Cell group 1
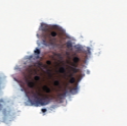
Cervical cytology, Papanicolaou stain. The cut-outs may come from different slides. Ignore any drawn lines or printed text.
The finding here is Gardnerella vaginalis (shift in flora suggestive of bacterial vaginosis).
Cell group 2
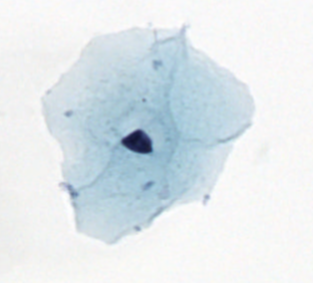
Read as intermediate squamous cell(s).
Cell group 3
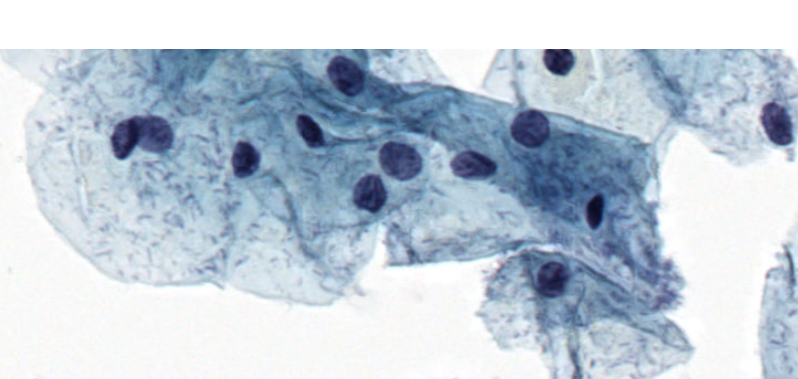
Intermediate squamous cell(s).
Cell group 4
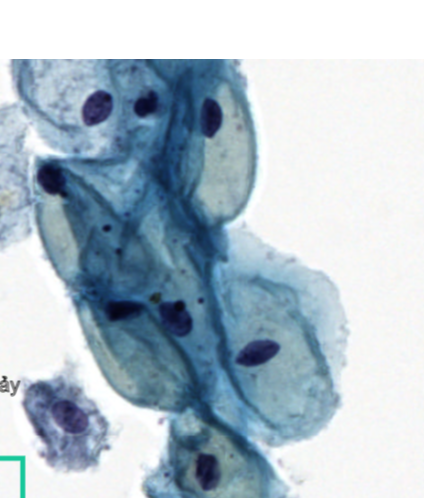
Interpretation: intermediate squamous cell(s).
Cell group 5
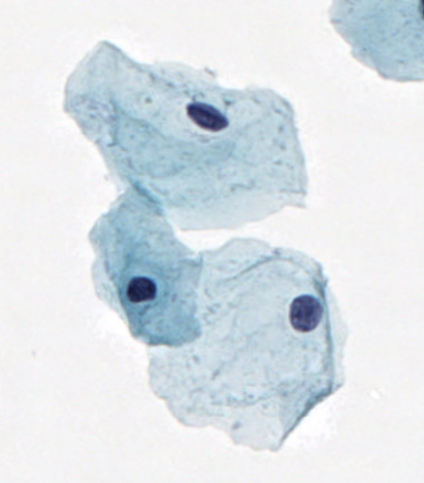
The finding here is intermediate squamous cell(s).